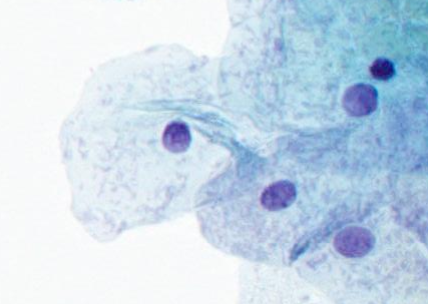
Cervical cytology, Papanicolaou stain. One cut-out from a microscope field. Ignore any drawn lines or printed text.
Finding: low-grade squamous intraepithelial lesion (LSIL)
Category: epithelial cell abnormality, squamous